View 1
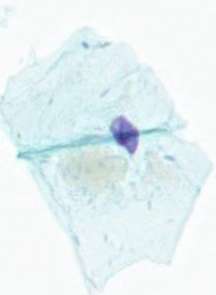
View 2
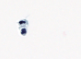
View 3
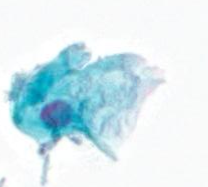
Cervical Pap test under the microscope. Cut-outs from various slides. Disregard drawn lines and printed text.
View 1: intermediate squamous cell(s)
View 2: neutrophil(s)
View 3: intermediate squamous cell(s)